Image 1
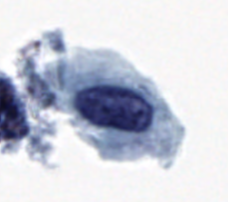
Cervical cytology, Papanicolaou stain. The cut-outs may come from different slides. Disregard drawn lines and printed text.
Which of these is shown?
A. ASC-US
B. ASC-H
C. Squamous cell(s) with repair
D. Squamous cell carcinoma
B. ASC-H
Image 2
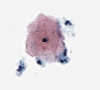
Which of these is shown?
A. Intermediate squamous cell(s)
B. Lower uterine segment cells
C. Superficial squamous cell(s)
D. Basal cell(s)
C. Superficial squamous cell(s)
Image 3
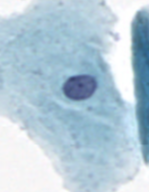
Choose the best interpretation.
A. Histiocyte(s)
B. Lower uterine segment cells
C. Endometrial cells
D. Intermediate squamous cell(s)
D. Intermediate squamous cell(s)